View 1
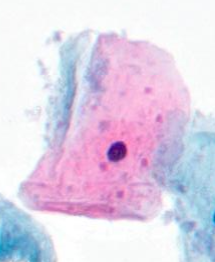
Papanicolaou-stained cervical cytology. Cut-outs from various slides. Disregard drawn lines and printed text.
Finding: superficial squamous cell(s)
Category: normal cellular component
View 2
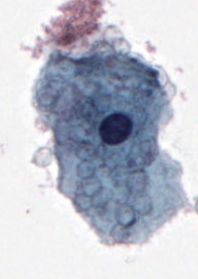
Finding: intermediate squamous cell(s)
Category: normal cellular component
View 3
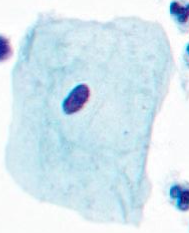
Finding: intermediate squamous cell(s)
Category: normal cellular component
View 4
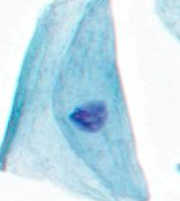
Finding: intermediate squamous cell(s)
Category: normal cellular component
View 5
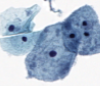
Finding: shift in flora suggestive of bacterial vaginosis
Category: organism
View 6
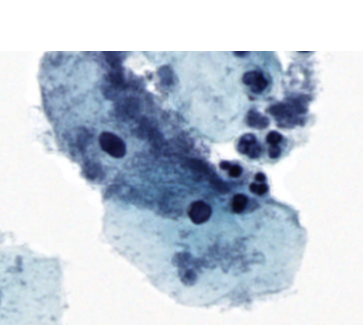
Finding: shift in flora suggestive of bacterial vaginosis
Category: organism